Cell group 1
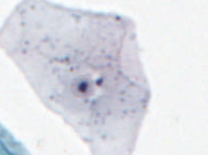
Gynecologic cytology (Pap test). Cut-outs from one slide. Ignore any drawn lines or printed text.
Superficial squamous cell(s).
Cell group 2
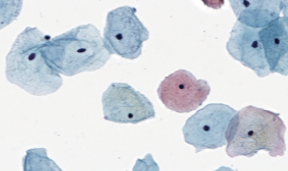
Seen here: superficial squamous cell(s) (category: normal cellular component).
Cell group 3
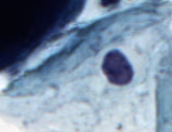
Read as intermediate squamous cell(s).
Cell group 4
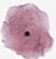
Read as superficial squamous cell(s).
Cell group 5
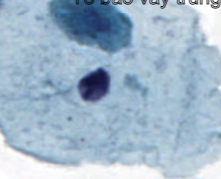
Intermediate squamous cell(s). Category: normal cellular component.
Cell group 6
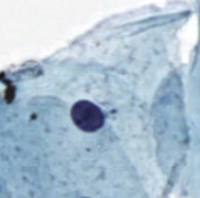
Intermediate squamous cell(s). Category: normal cellular component.
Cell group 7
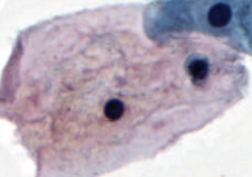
Superficial squamous cell(s). Category: normal cellular component.
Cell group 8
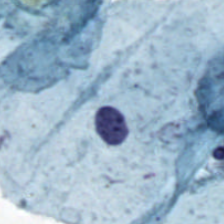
Seen here: intermediate squamous cell(s) (category: normal cellular component).